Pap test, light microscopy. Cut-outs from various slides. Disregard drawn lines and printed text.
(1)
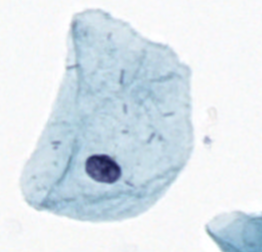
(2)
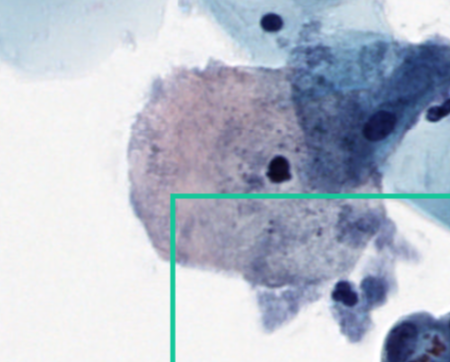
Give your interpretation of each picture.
Image 1: intermediate squamous cell(s)
Image 2: Gardnerella vaginalis (shift in flora suggestive of bacterial vaginosis)